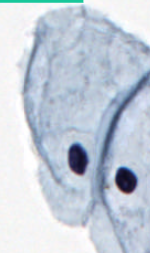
Papanicolaou-stained cervical cytology.
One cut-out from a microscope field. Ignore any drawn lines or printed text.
Superficial squamous cell(s).